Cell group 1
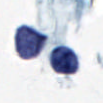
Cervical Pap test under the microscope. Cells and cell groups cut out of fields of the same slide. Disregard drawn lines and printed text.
Read as lymphocyte(s).
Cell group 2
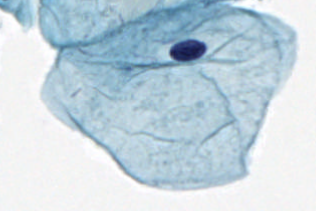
Seen here: intermediate squamous cell(s) (category: normal cellular component).
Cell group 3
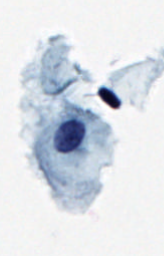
Seen here: intermediate squamous cell(s) (category: normal cellular component).
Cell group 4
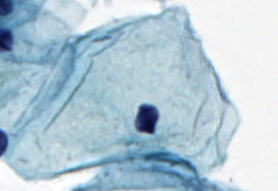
Read as intermediate squamous cell(s).
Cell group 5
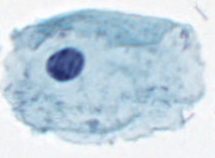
Intermediate squamous cell(s). Category: normal cellular component.
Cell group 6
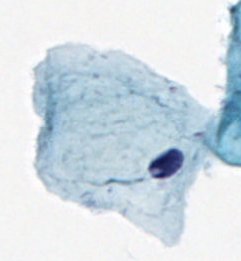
Interpretation: intermediate squamous cell(s).
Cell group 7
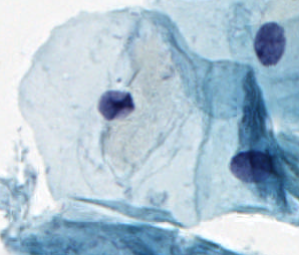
Interpretation: intermediate squamous cell(s).
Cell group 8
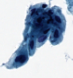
Read as squamous metaplasia.